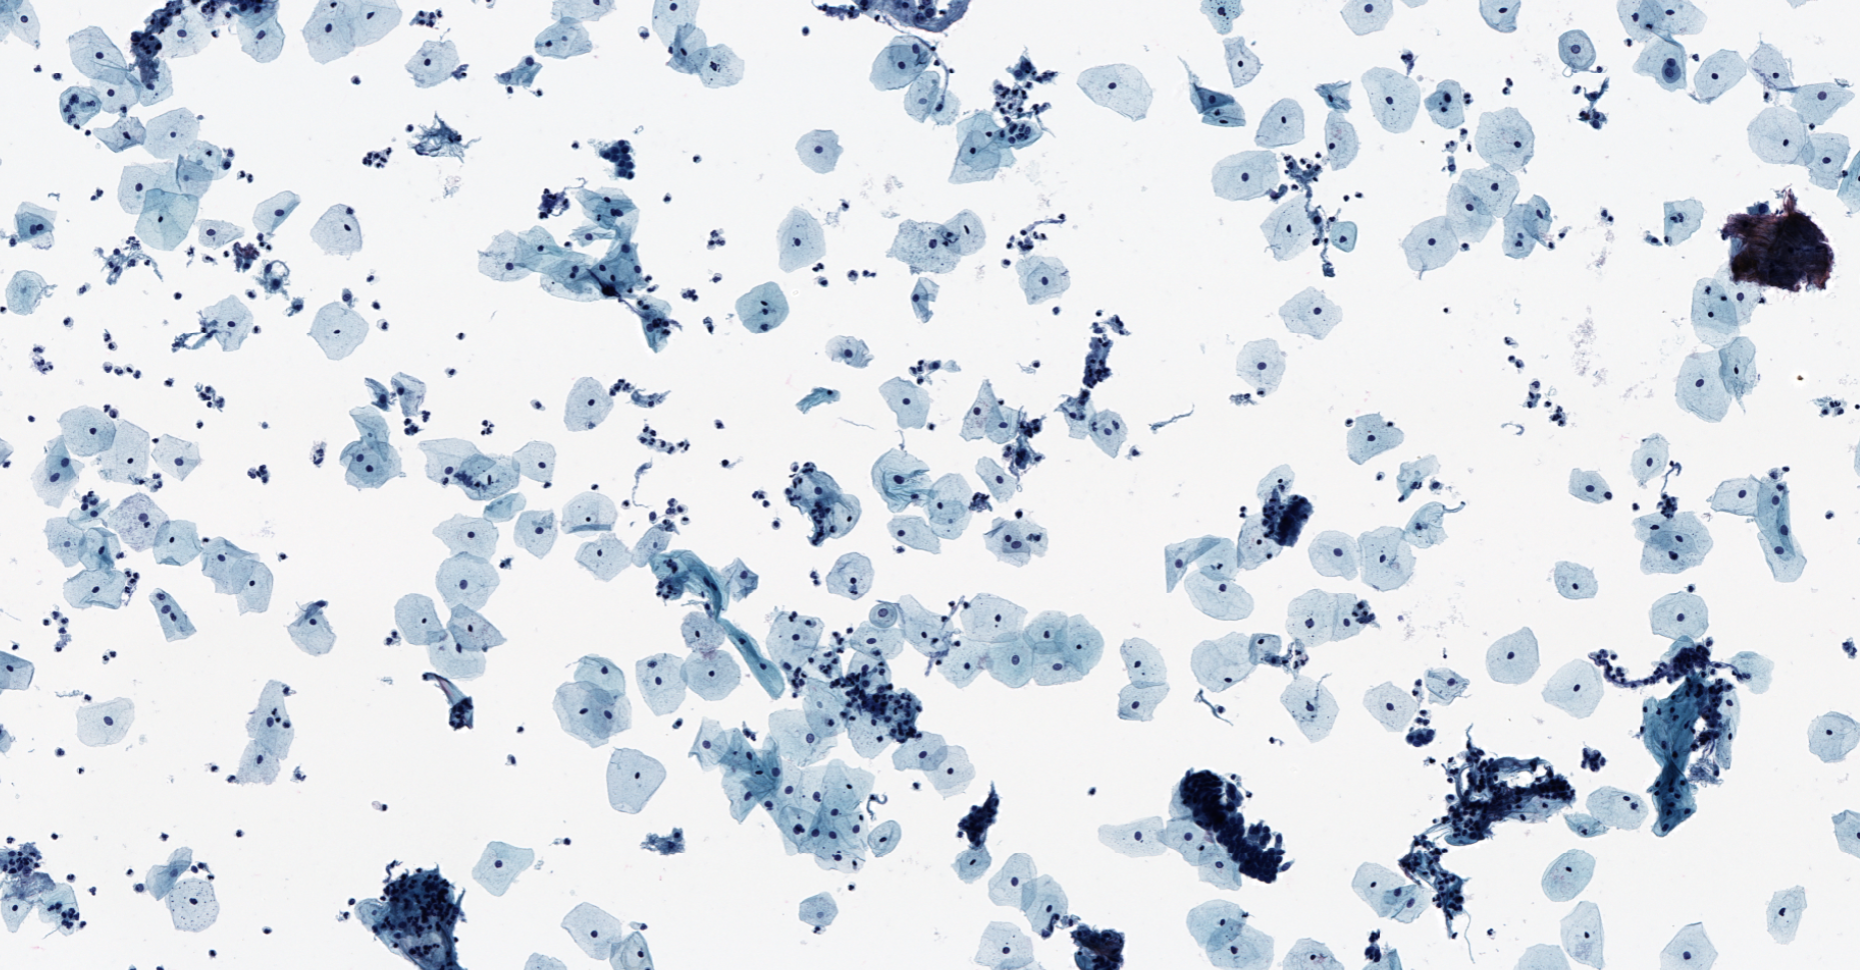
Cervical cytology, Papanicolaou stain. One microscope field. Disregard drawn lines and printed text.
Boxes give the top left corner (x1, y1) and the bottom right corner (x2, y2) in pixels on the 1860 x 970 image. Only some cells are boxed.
1. Neutrophil(s): x1=93, y1=335, x2=162, y2=395
2. Neutrophil(s): x1=225, y1=235, x2=269, y2=275
3. Neutrophil(s): x1=234, y1=450, x2=303, y2=509
4. Endocervical glandular cell(s): x1=573, y1=124, x2=648, y2=188
5. Neutrophil(s): x1=608, y1=370, x2=734, y2=459
6. Neutrophil(s): x1=643, y1=497, x2=707, y2=537
7. Neutrophil(s): x1=992, y1=49, x2=1065, y2=140
8. Endocervical glandular cell(s): x1=1158, y1=749, x2=1311, y2=893
9. Endocervical glandular cell(s): x1=1247, y1=468, x2=1332, y2=561
10. Neutrophil(s): x1=1278, y1=147, x2=1329, y2=192